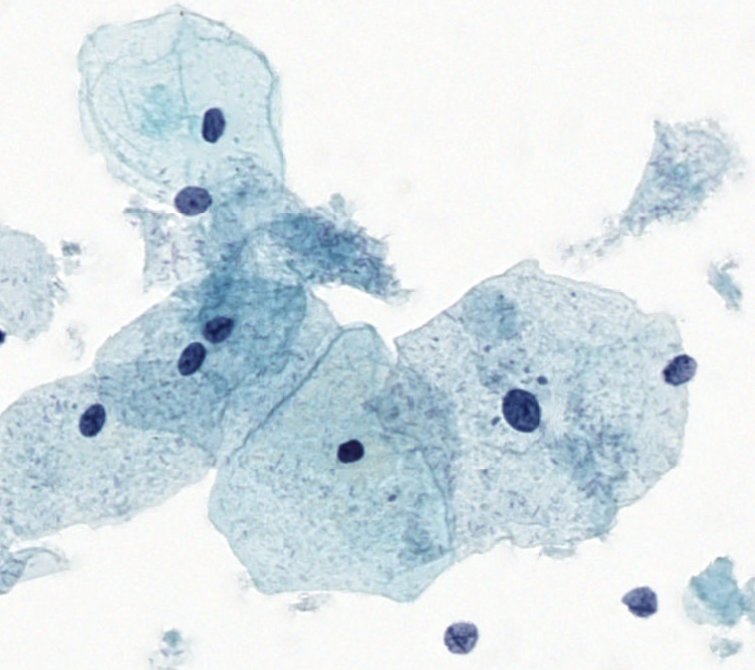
Cervical Pap test under the microscope.
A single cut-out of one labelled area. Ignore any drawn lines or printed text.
Gardnerella vaginalis.